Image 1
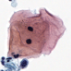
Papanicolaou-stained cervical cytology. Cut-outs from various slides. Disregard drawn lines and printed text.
{"finding": "superficial squamous cell(s)", "category": "normal cellular component"}
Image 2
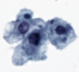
{"finding": "ASC-H", "category": "epithelial cell abnormality, squamous"}
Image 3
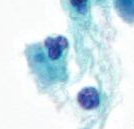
{"finding": "neutrophil(s)"}
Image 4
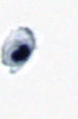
{"finding": "neutrophil(s)"}